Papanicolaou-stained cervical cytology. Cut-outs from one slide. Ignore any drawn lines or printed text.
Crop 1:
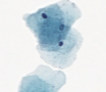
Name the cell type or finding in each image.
The finding here is superficial squamous cell(s).
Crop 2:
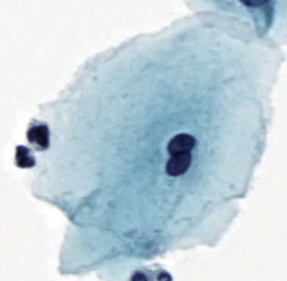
Intermediate squamous cell(s).
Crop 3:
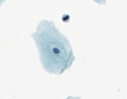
Read as superficial squamous cell(s).
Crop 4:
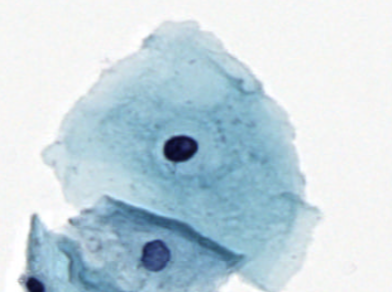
Superficial squamous cell(s). Category: normal cellular component.